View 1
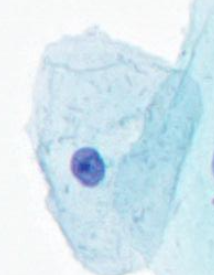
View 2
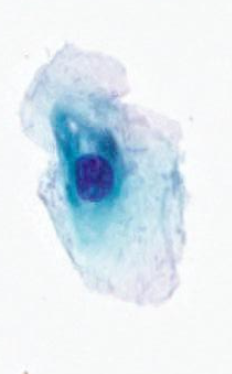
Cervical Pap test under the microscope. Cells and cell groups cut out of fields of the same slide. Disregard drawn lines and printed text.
View 1: intermediate squamous cell(s)
View 2: intermediate squamous cell(s)